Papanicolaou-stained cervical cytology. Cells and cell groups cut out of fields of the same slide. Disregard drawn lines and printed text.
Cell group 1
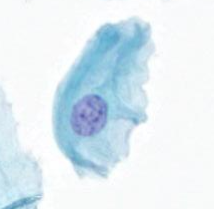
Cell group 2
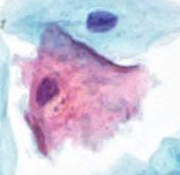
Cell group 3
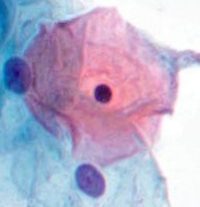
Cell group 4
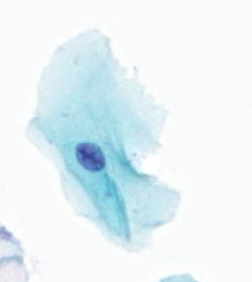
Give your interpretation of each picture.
Cell group 1: intermediate squamous cell(s)
Cell group 2: superficial squamous cell(s)
Cell group 3: superficial squamous cell(s)
Cell group 4: intermediate squamous cell(s)